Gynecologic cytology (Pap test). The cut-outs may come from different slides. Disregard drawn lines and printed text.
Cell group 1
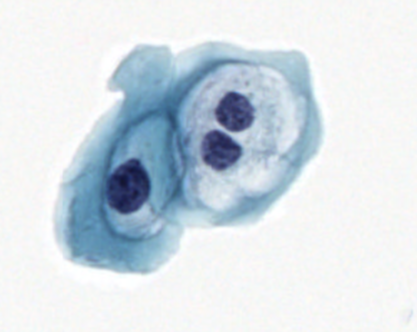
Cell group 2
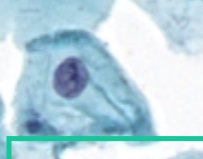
{"cell_group_1": "LSIL", "cell_group_2": "intermediate squamous cell(s)"}